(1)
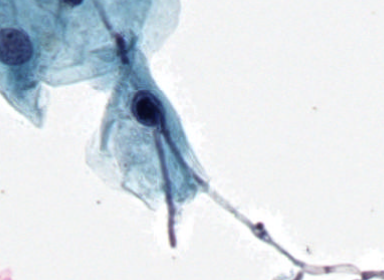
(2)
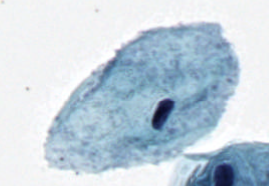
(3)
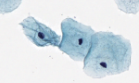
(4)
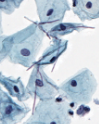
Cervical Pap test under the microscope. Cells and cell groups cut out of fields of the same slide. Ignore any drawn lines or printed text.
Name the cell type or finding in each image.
Image 1: fungal organisms morphologically consistent with Candida spp.
Image 2: superficial squamous cell(s)
Image 3: superficial squamous cell(s)
Image 4: fungal organisms morphologically consistent with Candida spp.